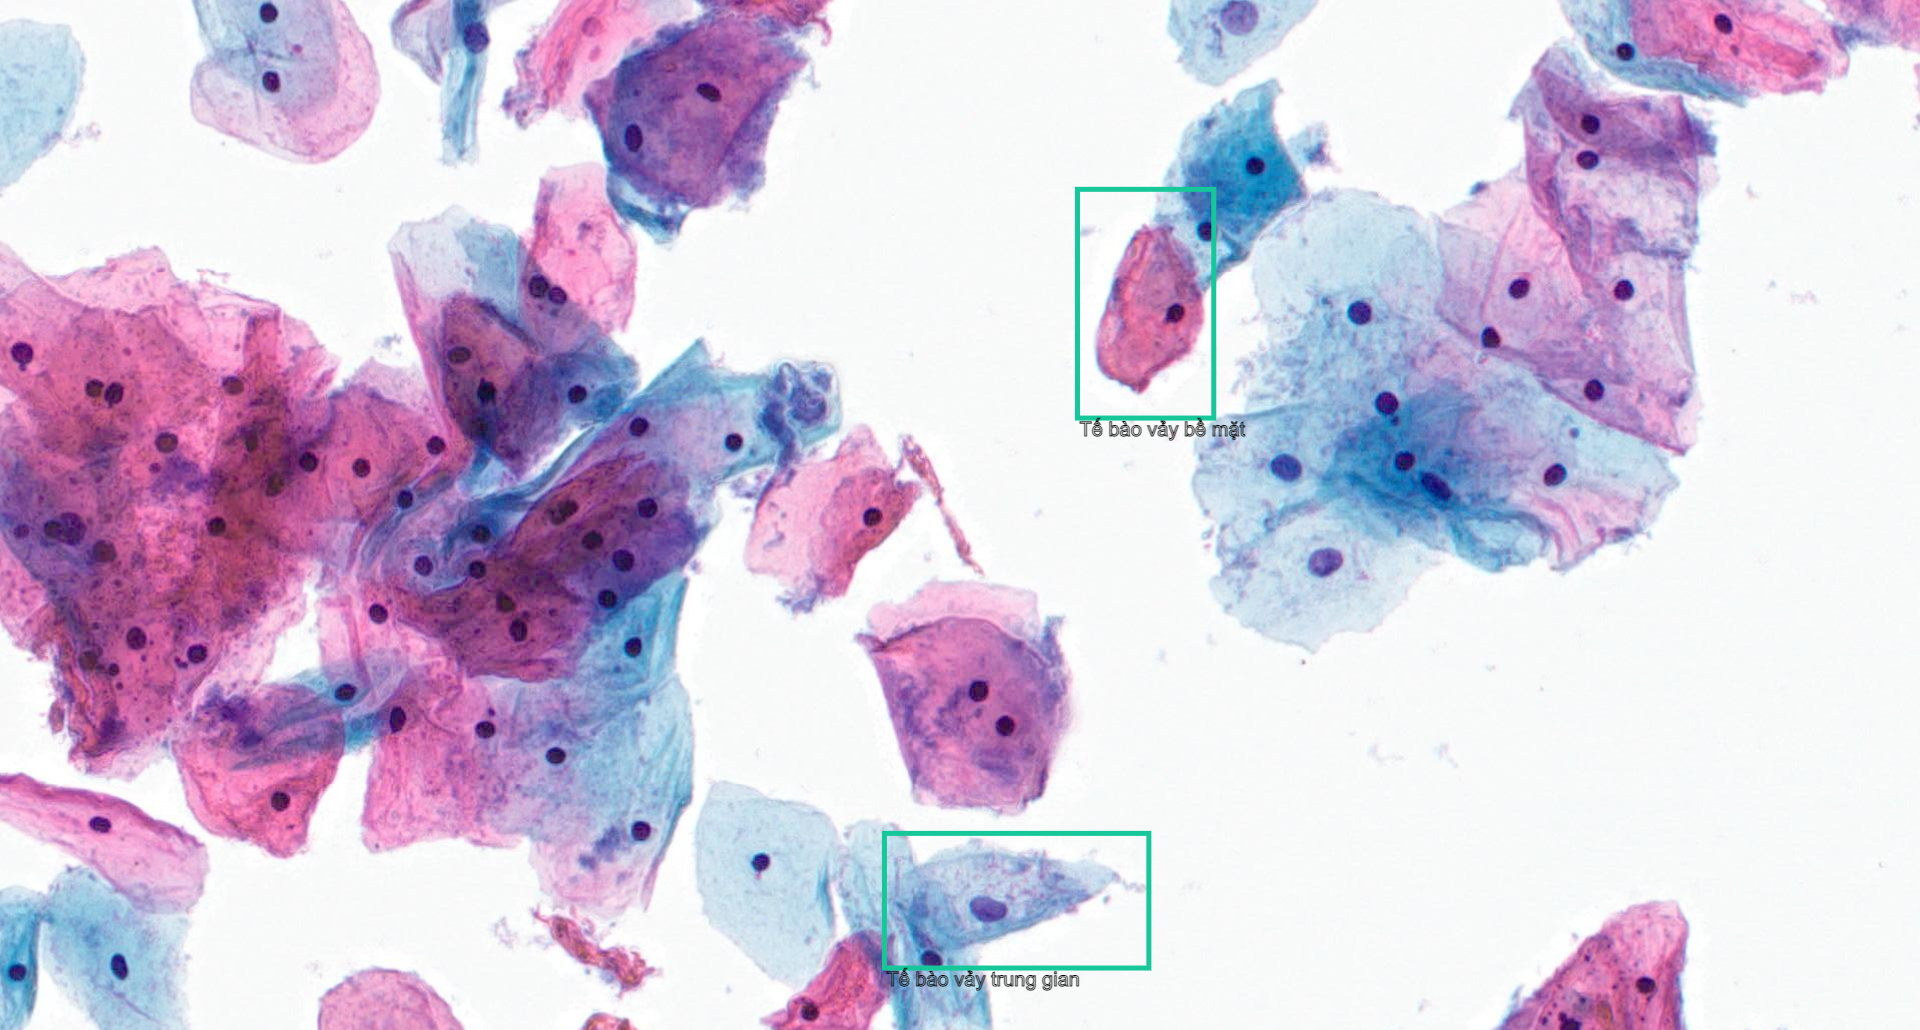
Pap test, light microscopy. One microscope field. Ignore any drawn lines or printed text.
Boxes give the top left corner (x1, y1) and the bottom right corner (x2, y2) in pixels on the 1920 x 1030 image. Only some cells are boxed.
1. Superficial squamous cell(s): x1=678, y1=752, x2=854, y2=996
2. ASC-US: x1=884, y1=833, x2=1149, y2=968
3. Superficial squamous cell(s): x1=1077, y1=189, x2=1214, y2=418